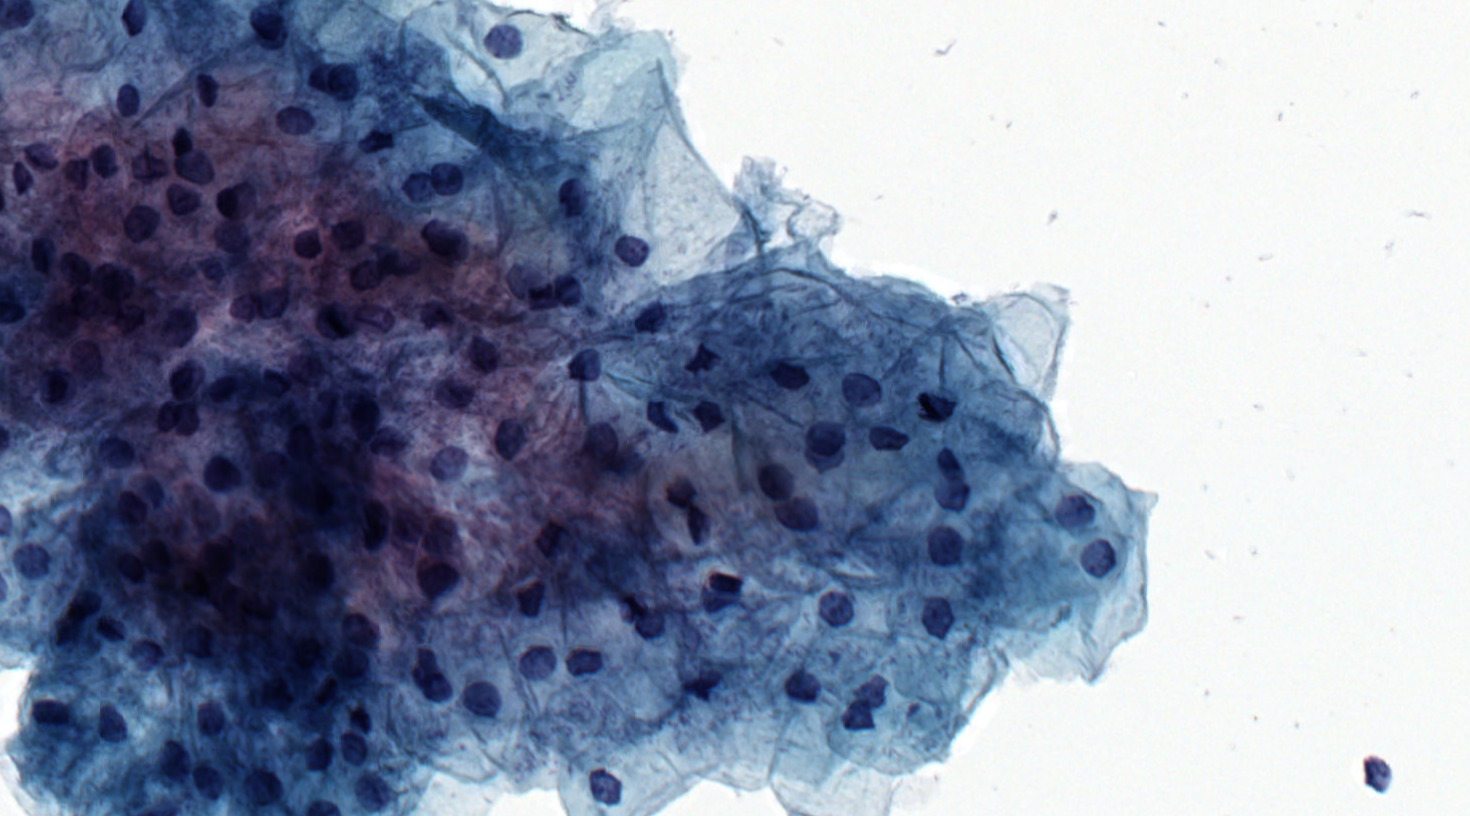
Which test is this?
Pap test, light microscopy.
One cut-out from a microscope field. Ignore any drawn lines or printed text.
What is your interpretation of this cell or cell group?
Read as superficial squamous cell(s).